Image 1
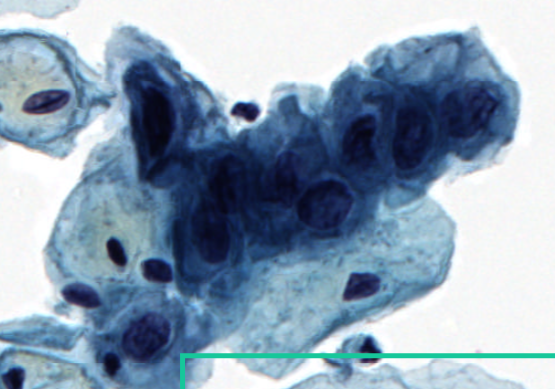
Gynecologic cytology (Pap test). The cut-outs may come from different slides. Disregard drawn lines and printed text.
Finding: LSIL
Category: epithelial cell abnormality, squamous
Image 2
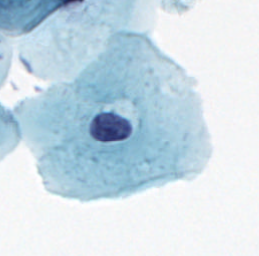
Finding: intermediate squamous cell(s)
Category: normal cellular component
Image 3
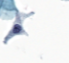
Finding: atypical glandular cells, favor neoplastic (AGC-FN)
Category: epithelial cell abnormality, glandular
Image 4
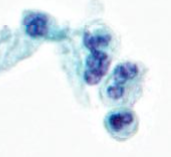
Finding: neutrophil(s)
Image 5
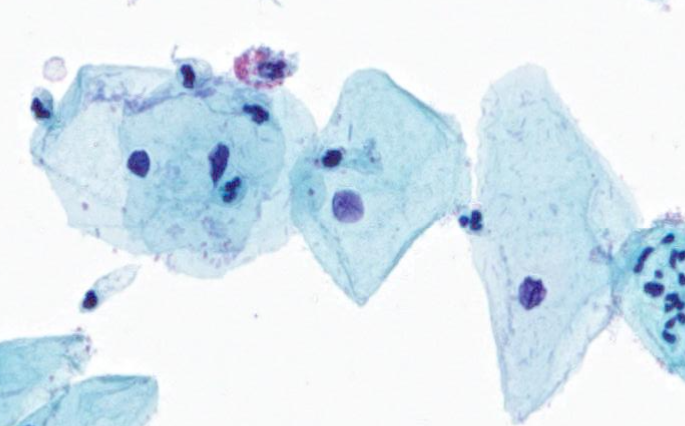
Finding: intermediate squamous cell(s)
Category: normal cellular component
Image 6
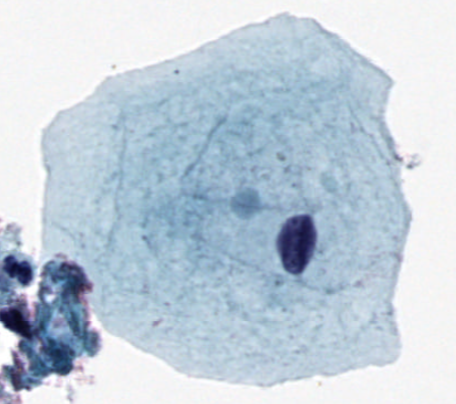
Finding: intermediate squamous cell(s)
Category: normal cellular component